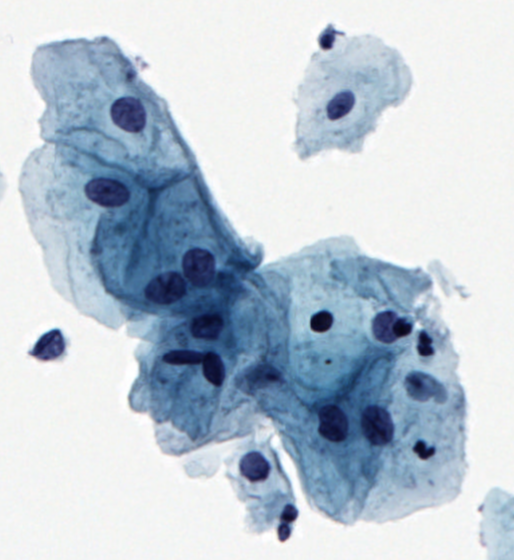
Pap test, light microscopy.
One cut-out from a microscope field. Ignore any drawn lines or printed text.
{"finding": "intermediate squamous cell(s)", "category": "normal cellular component"}